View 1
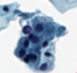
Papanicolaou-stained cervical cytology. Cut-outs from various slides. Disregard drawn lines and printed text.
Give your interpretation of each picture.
Squamous metaplasia. Category: non-neoplastic finding.
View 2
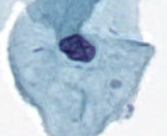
The finding here is intermediate squamous cell(s).
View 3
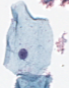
This shows intermediate squamous cell(s).
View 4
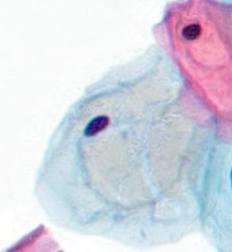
Interpretation: superficial squamous cell(s).
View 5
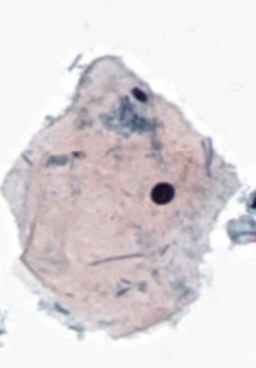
This shows superficial squamous cell(s).
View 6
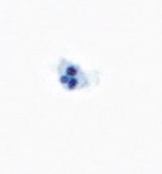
Interpretation: neutrophil(s).
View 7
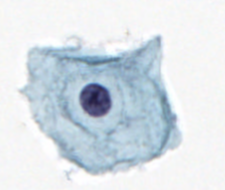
Intermediate squamous cell(s).
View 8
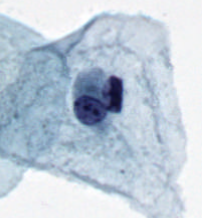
Seen here: intermediate squamous cell(s) (category: normal cellular component).